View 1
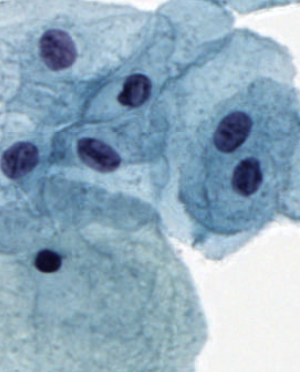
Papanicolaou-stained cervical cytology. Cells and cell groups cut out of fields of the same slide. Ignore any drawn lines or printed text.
This shows intermediate squamous cell(s).
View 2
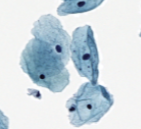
Intermediate squamous cell(s). Category: normal cellular component.
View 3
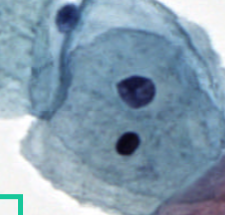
Read as intermediate squamous cell(s).
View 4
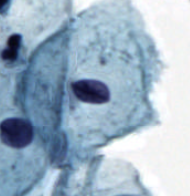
The finding here is atypical squamous cells of undetermined significance (ASC-US).
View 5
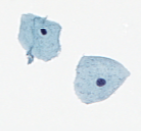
Intermediate squamous cell(s). Category: normal cellular component.